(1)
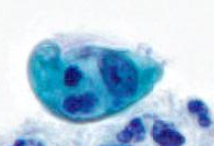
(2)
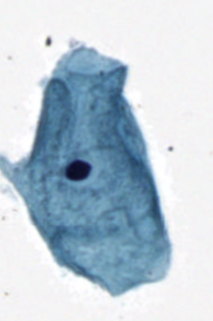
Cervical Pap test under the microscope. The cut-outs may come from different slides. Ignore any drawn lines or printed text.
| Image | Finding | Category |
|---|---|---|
| 1 | squamous metaplasia | non-neoplastic finding |
| 2 | superficial squamous cell(s) | normal cellular component |